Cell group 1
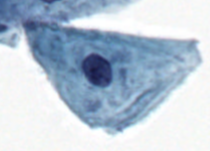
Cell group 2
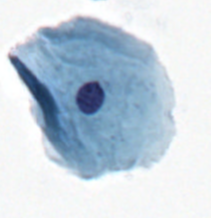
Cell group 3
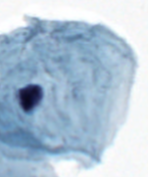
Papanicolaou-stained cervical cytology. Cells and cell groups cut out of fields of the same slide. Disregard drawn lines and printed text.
Cell group 1: intermediate squamous cell(s)
Cell group 2: intermediate squamous cell(s)
Cell group 3: superficial squamous cell(s)